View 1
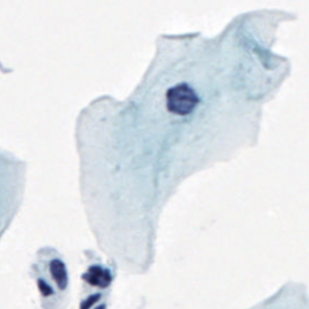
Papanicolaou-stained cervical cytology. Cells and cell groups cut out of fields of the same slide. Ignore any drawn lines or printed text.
{"finding": "superficial squamous cell(s)", "category": "normal cellular component"}
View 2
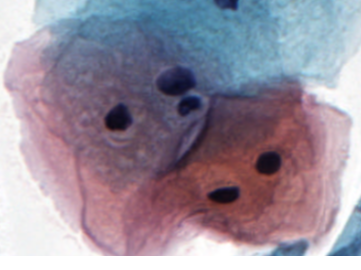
{"finding": "superficial squamous cell(s)", "category": "normal cellular component"}
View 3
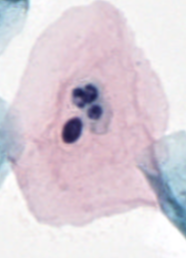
{"finding": "superficial squamous cell(s)", "category": "normal cellular component"}